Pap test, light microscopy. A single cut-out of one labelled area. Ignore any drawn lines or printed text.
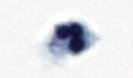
Interpretation: neutrophil(s).